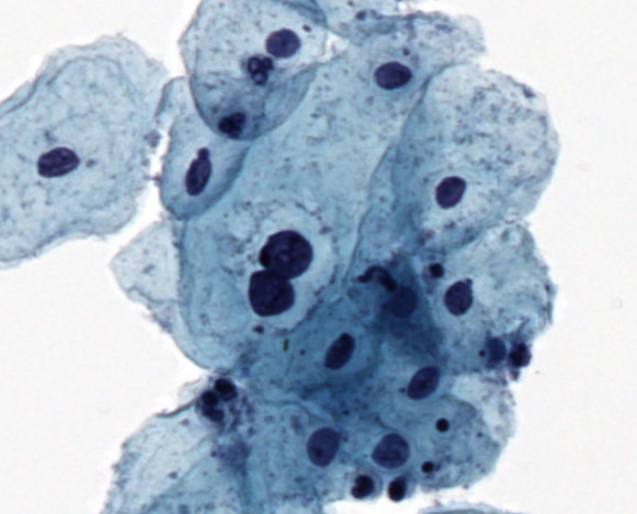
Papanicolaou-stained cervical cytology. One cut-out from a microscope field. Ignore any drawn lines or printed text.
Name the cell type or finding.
Atypical squamous cells of undetermined significance (ASC-US).